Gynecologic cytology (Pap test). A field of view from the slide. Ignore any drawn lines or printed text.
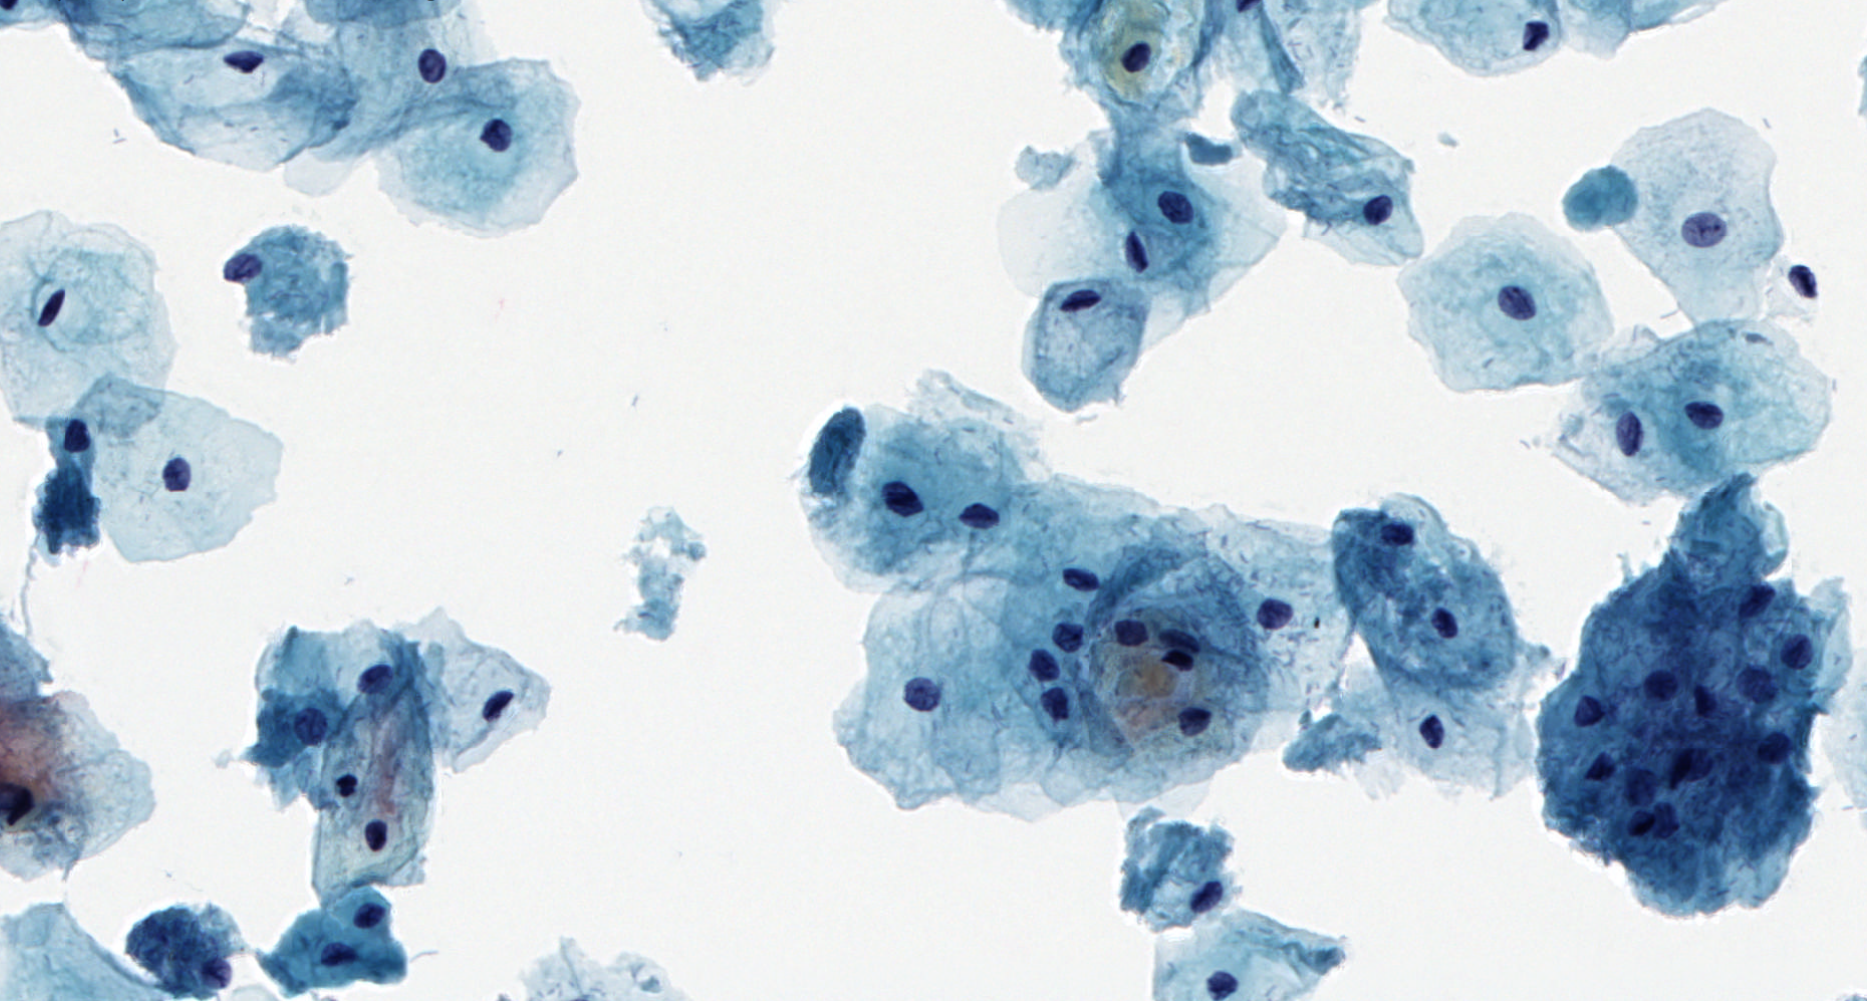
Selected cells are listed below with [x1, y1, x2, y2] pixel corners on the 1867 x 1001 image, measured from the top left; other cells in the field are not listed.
1. Intermediate squamous cell(s): [62, 367, 302, 574]
2. Intermediate squamous cell(s): [1395, 191, 1635, 409]